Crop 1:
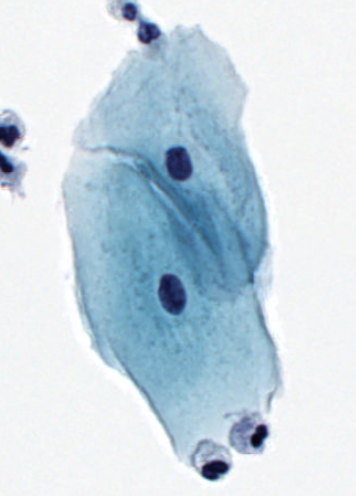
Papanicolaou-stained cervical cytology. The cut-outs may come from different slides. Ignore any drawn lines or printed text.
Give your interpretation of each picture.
The finding here is intermediate squamous cell(s).
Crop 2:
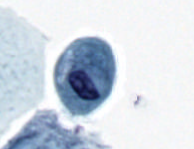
This shows parabasal cell(s).